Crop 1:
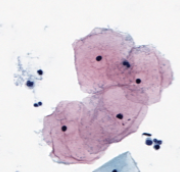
Papanicolaou-stained cervical cytology.
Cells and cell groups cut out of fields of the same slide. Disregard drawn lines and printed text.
This shows superficial squamous cell(s).
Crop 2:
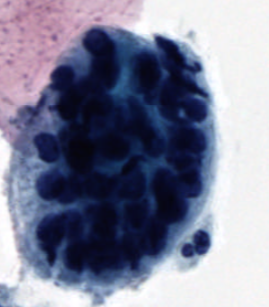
Seen here: endocervical cell(s) (category: normal cellular component).
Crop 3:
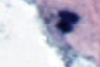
This shows neutrophil(s).
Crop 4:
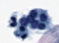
This shows endocervical cell(s).
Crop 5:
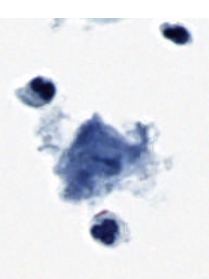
This shows neutrophil(s).